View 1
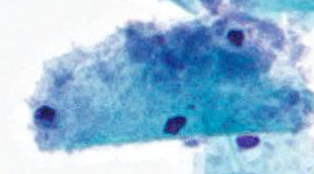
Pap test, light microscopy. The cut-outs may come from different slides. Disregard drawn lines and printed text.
Finding: Gardnerella vaginalis (shift in flora suggestive of bacterial vaginosis)
Category: organism
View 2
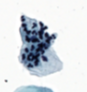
Finding: polymorphonuclear neutrophil(s)
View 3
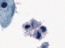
Finding: Trichomonas vaginalis
Category: organism
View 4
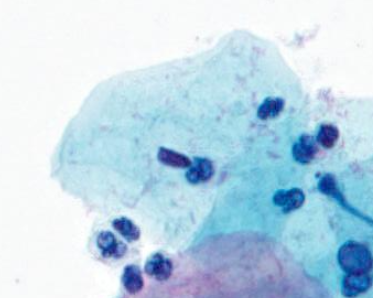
Finding: superficial squamous cell(s)
Category: normal cellular component
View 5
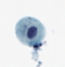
Finding: squamous metaplasia
Category: non-neoplastic finding
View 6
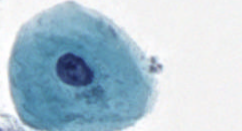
Finding: intermediate squamous cell(s)
Category: normal cellular component
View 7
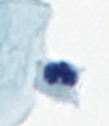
Finding: polymorphonuclear neutrophil(s)
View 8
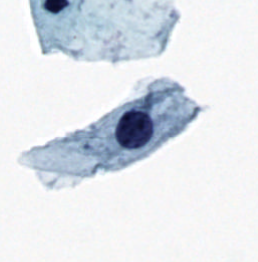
Finding: intermediate squamous cell(s)
Category: normal cellular component